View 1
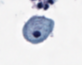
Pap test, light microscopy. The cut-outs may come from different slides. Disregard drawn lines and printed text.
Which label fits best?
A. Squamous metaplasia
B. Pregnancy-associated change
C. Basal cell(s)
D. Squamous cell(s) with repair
A. Squamous metaplasia
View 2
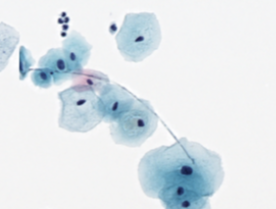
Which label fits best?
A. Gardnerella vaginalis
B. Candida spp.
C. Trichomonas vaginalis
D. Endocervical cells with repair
B. Candida spp.
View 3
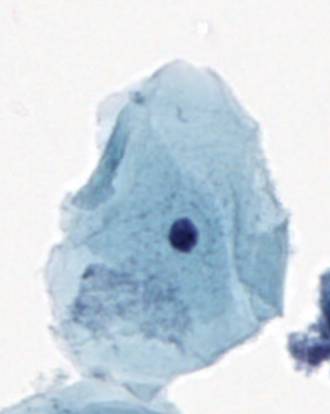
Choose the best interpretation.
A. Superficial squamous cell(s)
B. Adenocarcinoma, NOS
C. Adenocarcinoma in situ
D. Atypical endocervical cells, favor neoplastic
A. Superficial squamous cell(s)